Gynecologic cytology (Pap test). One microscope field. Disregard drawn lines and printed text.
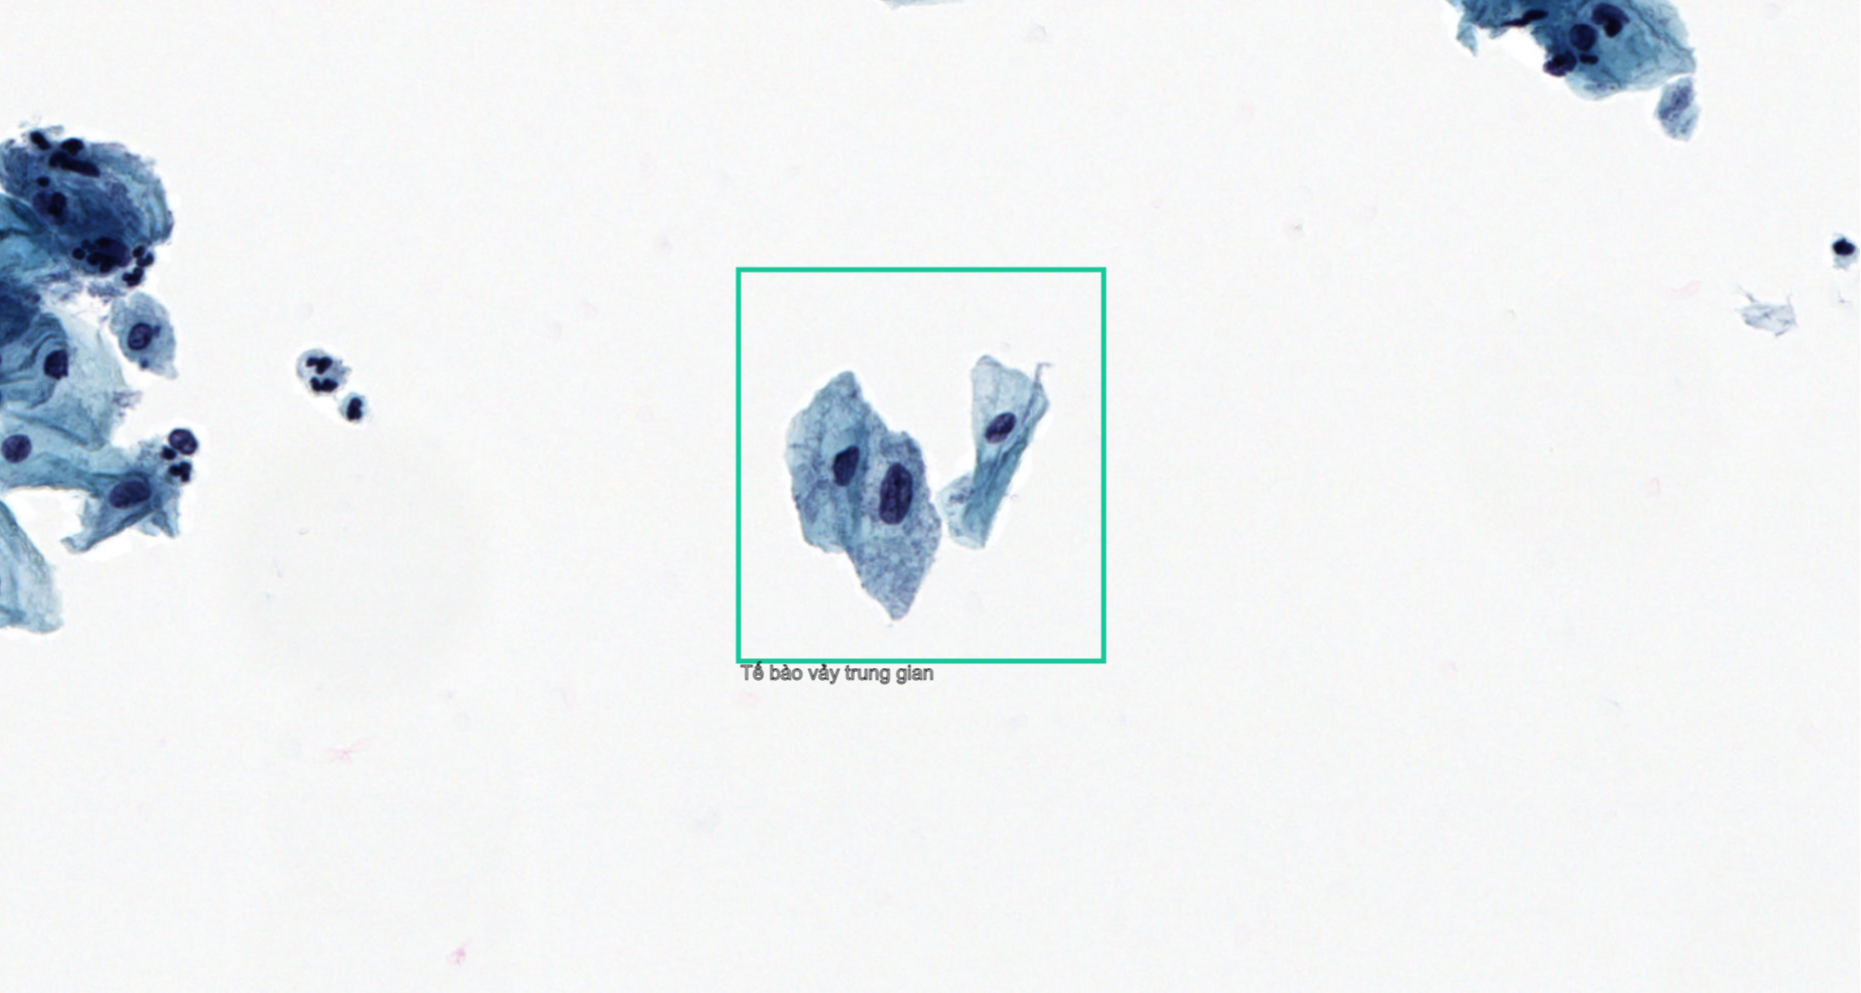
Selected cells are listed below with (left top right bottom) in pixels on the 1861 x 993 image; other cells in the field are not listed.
Neutrophil(s) at (249 311 438 497)
Intermediate squamous cell(s) at (739 270 1104 662)
Neutrophil(s) at (1817 209 1861 292)